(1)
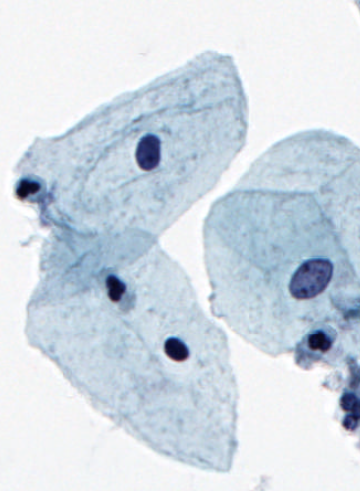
Cervical cytology, Papanicolaou stain.
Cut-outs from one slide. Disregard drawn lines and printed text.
{"finding": "intermediate squamous cell(s)", "category": "normal cellular component"}
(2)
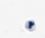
{"finding": "neutrophil(s)"}
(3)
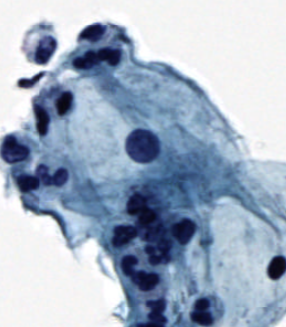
{"finding": "intermediate squamous cell(s)", "category": "normal cellular component"}
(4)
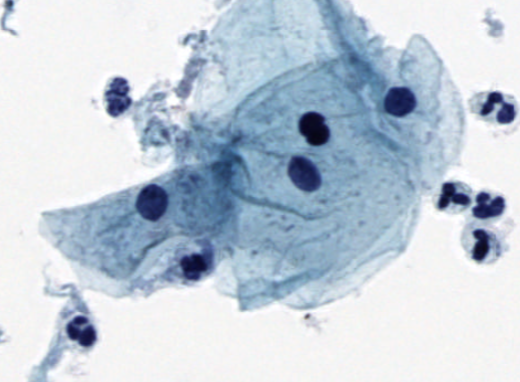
{"finding": "intermediate squamous cell(s)", "category": "normal cellular component"}
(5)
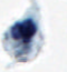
{"finding": "neutrophil(s)"}